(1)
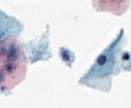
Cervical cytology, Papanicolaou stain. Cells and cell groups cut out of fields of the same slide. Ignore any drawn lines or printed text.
{"finding": "Trichomonas vaginalis", "category": "organism"}
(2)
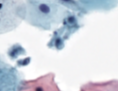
{"finding": "Trichomonas vaginalis", "category": "organism"}
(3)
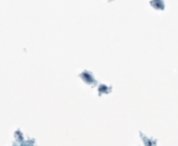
{"finding": "Trichomonas vaginalis", "category": "organism"}
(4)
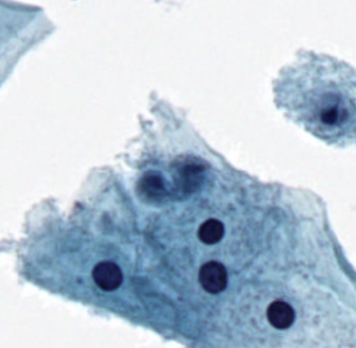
{"finding": "Trichomonas vaginalis", "category": "organism"}